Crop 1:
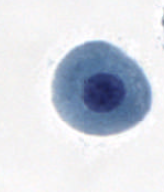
Cervical Pap test under the microscope.
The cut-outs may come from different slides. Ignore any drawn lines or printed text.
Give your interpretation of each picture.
Interpretation: parabasal cell(s).
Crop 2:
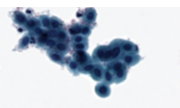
Read as parabasal cell(s).
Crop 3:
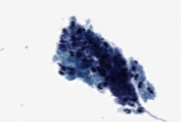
This shows polymorphonuclear neutrophil(s).